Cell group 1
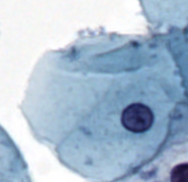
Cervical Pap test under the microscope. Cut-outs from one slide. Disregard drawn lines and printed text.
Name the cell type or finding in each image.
Seen here: intermediate squamous cell(s) (category: normal cellular component).
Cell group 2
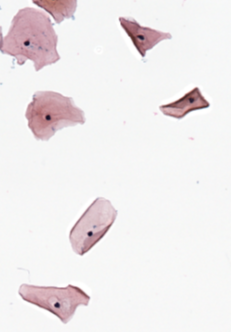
The finding here is superficial squamous cell(s).
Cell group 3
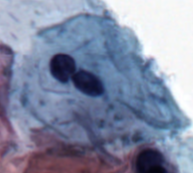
Interpretation: intermediate squamous cell(s).
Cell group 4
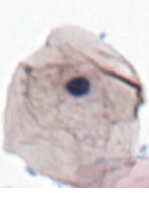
Interpretation: superficial squamous cell(s).
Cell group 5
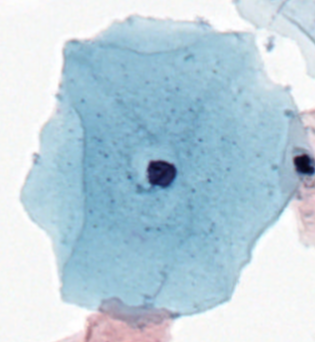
The finding here is intermediate squamous cell(s).
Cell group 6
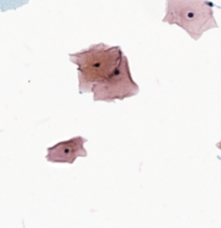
Seen here: superficial squamous cell(s) (category: normal cellular component).
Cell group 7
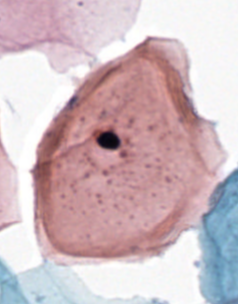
Superficial squamous cell(s).
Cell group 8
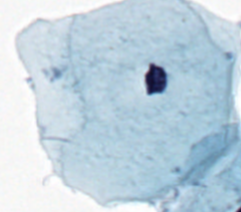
Interpretation: superficial squamous cell(s).